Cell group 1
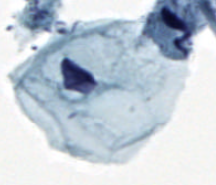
Papanicolaou-stained cervical cytology.
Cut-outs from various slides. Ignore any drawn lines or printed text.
This shows intermediate squamous cell(s).
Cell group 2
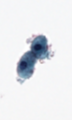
Read as parabasal cell(s).
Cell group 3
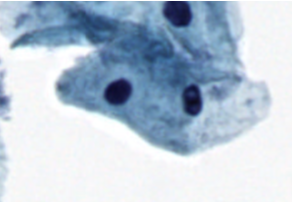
Read as intermediate squamous cell(s).
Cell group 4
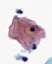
Seen here: superficial squamous cell(s) (category: normal cellular component).
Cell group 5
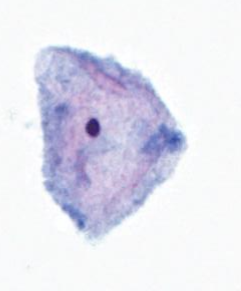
The finding here is Gardnerella vaginalis.